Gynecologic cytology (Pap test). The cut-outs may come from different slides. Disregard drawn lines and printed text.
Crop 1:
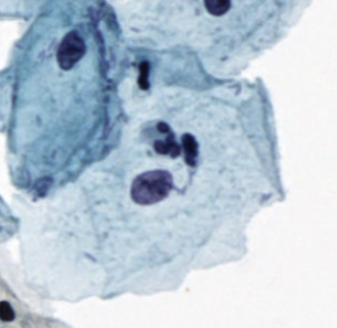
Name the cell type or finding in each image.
This shows intermediate squamous cell(s).
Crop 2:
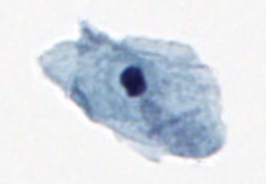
Seen here: intermediate squamous cell(s) (category: normal cellular component).
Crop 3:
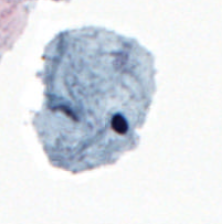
Superficial squamous cell(s).
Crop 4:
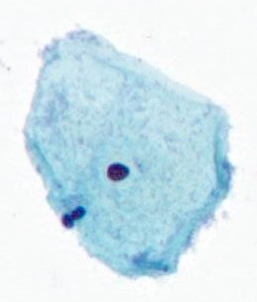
The finding here is superficial squamous cell(s).
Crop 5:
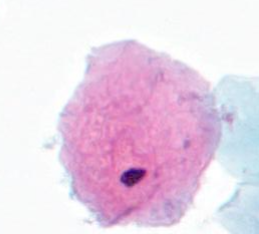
This shows superficial squamous cell(s).
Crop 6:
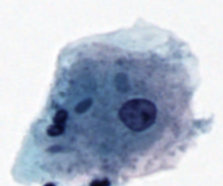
Seen here: squamous cell(s) with repair (category: non-neoplastic finding).
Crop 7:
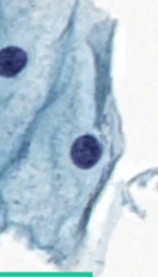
The finding here is intermediate squamous cell(s).
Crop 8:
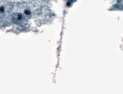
Interpretation: Candida spp.